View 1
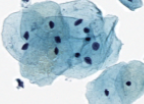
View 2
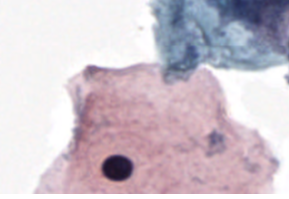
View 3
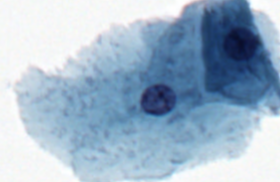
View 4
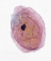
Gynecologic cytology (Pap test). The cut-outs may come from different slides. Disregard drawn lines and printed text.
View 1: intermediate squamous cell(s)
View 2: superficial squamous cell(s)
View 3: intermediate squamous cell(s)
View 4: superficial squamous cell(s)